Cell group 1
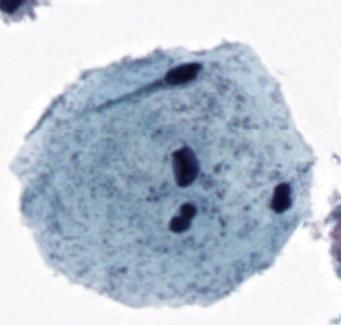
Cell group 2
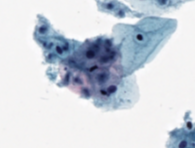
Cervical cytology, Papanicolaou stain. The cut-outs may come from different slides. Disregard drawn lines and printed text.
{"cell_group_1": "superficial squamous cell(s)", "cell_group_2": "Trichomonas vaginalis"}